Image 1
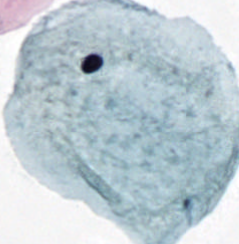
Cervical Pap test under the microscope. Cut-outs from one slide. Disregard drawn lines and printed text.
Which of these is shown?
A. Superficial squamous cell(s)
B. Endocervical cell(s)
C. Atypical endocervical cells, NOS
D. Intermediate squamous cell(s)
A. Superficial squamous cell(s)
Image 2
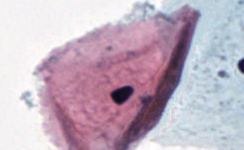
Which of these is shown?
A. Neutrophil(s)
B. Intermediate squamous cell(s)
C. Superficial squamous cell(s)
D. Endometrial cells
C. Superficial squamous cell(s)
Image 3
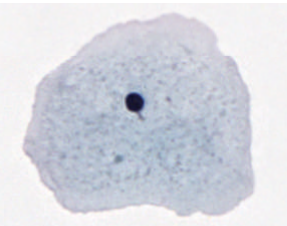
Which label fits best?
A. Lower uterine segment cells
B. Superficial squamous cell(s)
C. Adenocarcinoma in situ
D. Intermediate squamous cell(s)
B. Superficial squamous cell(s)